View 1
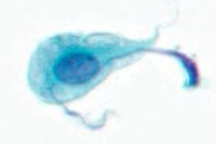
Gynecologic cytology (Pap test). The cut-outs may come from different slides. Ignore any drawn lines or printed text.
{"finding": "squamous metaplasia", "category": "non-neoplastic finding"}
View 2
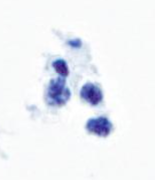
{"finding": "neutrophil(s)"}
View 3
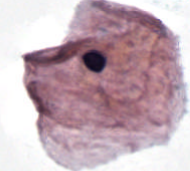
{"finding": "superficial squamous cell(s)", "category": "normal cellular component"}
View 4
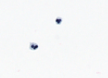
{"finding": "neutrophil(s)"}
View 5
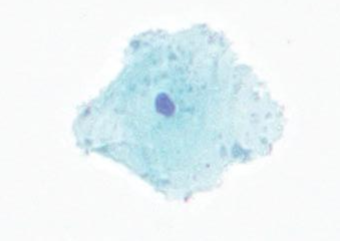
{"finding": "superficial squamous cell(s)", "category": "normal cellular component"}
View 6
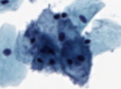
{"finding": "Gardnerella vaginalis", "category": "organism"}